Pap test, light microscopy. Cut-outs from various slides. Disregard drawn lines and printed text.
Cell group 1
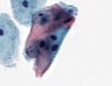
Seen here: Gardnerella vaginalis (shift in flora suggestive of bacterial vaginosis) (category: organism).
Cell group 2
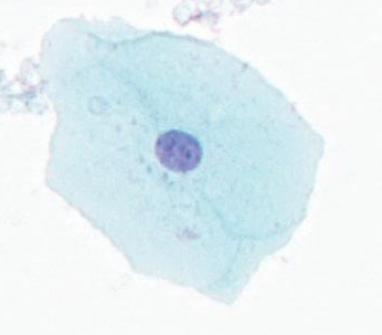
The finding here is intermediate squamous cell(s).
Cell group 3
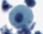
Read as parabasal cell(s).
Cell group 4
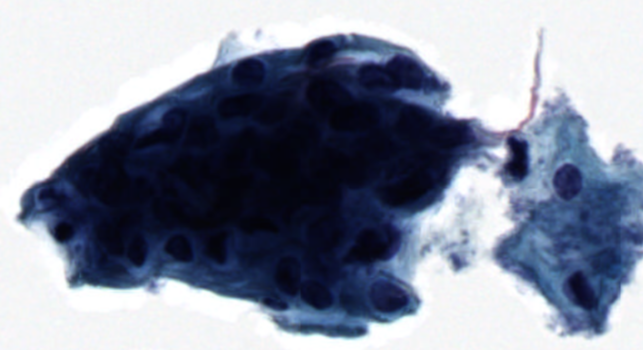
Read as Candida spp.
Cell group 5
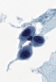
Seen here: HSIL (category: epithelial cell abnormality, squamous).
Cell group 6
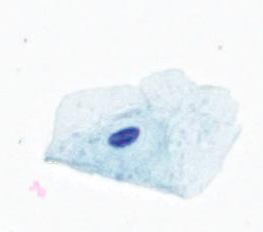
Interpretation: superficial squamous cell(s).